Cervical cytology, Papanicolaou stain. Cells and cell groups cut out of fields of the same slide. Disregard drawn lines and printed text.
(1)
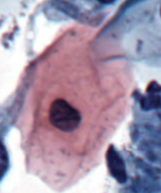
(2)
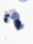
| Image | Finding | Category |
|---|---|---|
| 1 | atypical squamous cells of undetermined significance (ASC-US) | epithelial cell abnormality, squamous |
| 2 | endocervical glandular cell(s) | normal cellular component |